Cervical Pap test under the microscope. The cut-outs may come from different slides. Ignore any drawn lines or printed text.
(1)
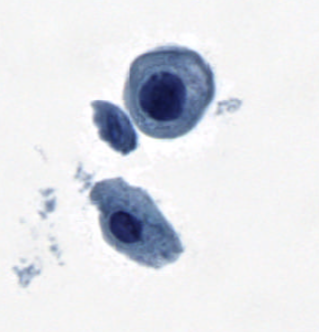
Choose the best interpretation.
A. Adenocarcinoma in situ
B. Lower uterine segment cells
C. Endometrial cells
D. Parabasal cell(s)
D. Parabasal cell(s)
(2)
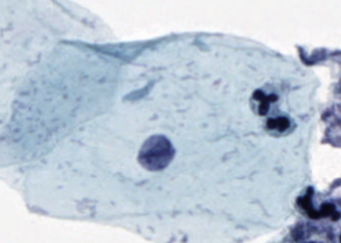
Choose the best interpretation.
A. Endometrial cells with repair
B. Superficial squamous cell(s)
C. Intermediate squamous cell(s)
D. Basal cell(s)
C. Intermediate squamous cell(s)